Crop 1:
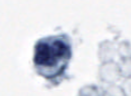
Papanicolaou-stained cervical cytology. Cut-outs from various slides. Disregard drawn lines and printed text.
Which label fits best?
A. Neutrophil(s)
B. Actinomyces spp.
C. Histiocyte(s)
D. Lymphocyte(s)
A. Neutrophil(s)
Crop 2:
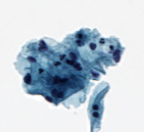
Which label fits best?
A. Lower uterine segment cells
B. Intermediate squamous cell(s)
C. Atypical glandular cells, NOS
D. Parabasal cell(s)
B. Intermediate squamous cell(s)